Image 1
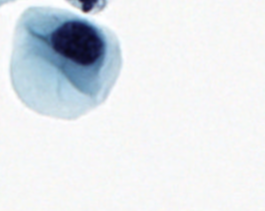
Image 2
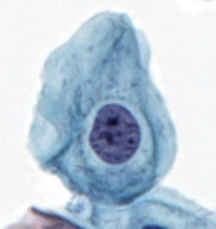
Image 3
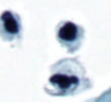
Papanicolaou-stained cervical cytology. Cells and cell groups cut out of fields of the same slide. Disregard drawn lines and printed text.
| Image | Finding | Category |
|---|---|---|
| 1 | atypical squamous cells of undetermined significance (ASC-US) | epithelial cell abnormality, squamous |
| 2 | LSIL | epithelial cell abnormality, squamous |
| 3 | polymorphonuclear neutrophil(s) | - |